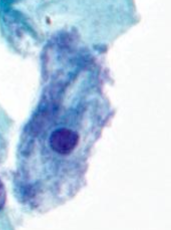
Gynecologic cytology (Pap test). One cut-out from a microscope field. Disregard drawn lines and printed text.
The finding here is shift in flora suggestive of bacterial vaginosis.